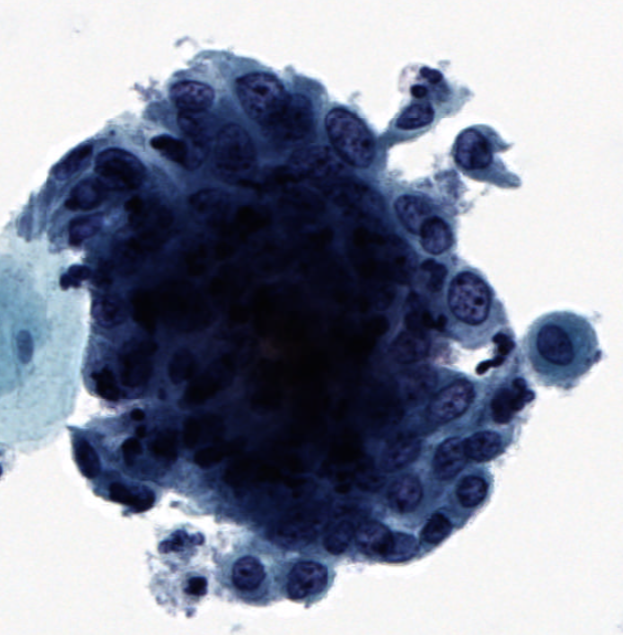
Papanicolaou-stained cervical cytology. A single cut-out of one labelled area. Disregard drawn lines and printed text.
Finding: ASC-H
Category: epithelial cell abnormality, squamous